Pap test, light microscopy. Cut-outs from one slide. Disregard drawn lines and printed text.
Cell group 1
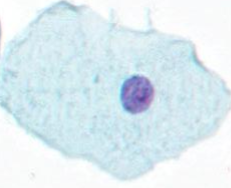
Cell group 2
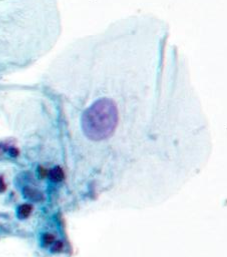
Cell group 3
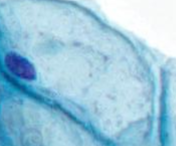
Cell group 1: intermediate squamous cell(s)
Cell group 2: intermediate squamous cell(s)
Cell group 3: superficial squamous cell(s)